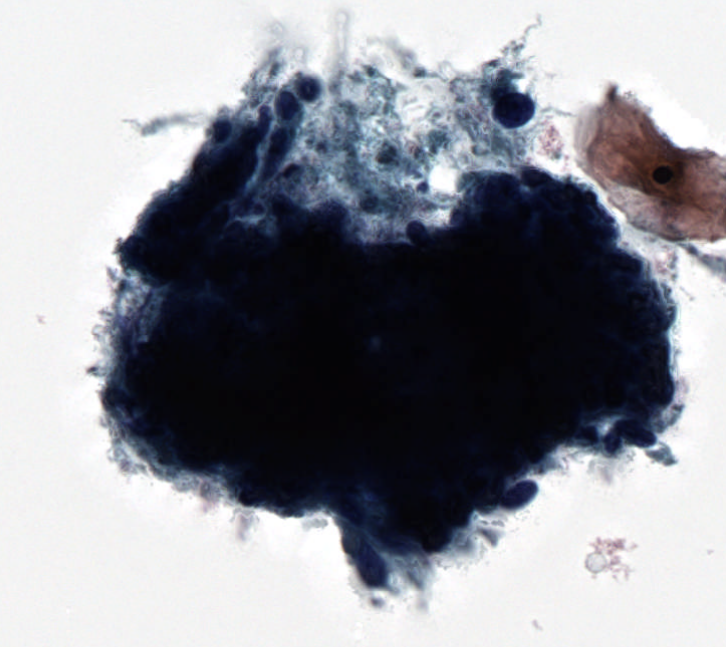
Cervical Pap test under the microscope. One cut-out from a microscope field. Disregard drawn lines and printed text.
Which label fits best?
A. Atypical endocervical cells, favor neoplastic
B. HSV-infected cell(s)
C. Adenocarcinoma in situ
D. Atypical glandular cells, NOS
D. Atypical glandular cells, NOS